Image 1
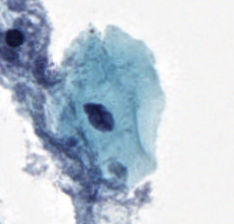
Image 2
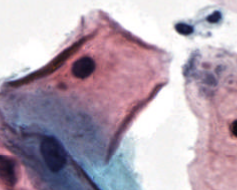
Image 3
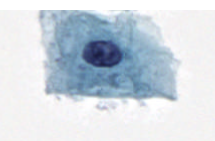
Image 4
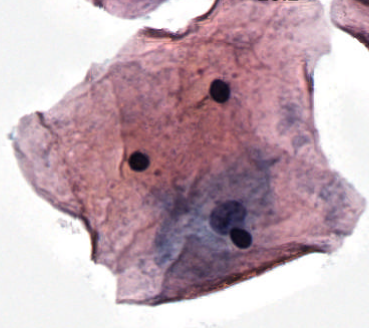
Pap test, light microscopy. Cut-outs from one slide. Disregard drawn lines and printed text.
Image 1: intermediate squamous cell(s)
Image 2: superficial squamous cell(s)
Image 3: intermediate squamous cell(s)
Image 4: superficial squamous cell(s)